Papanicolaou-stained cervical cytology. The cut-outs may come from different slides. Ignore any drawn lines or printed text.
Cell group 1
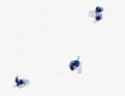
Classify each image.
Read as neutrophil(s).
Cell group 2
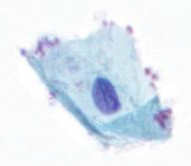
Intermediate squamous cell(s). Category: normal cellular component.
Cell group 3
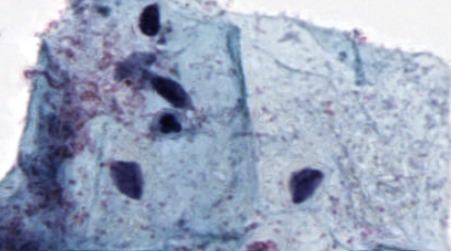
Interpretation: intermediate squamous cell(s).
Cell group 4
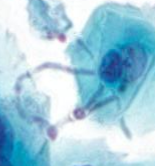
Seen here: Candida spp. (category: organism).
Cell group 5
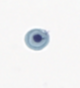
The finding here is parabasal cell(s).
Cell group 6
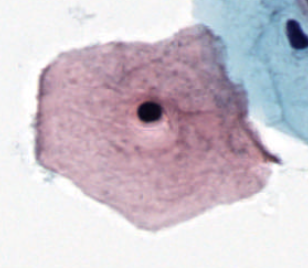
Interpretation: Gardnerella vaginalis (shift in flora suggestive of bacterial vaginosis).
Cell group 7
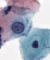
This shows ASC-US.
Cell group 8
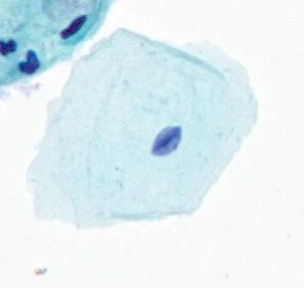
This shows intermediate squamous cell(s).